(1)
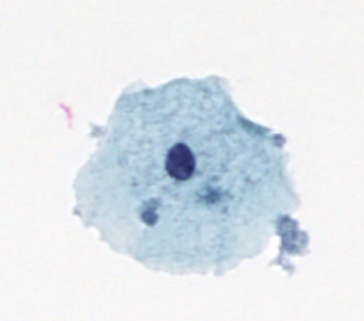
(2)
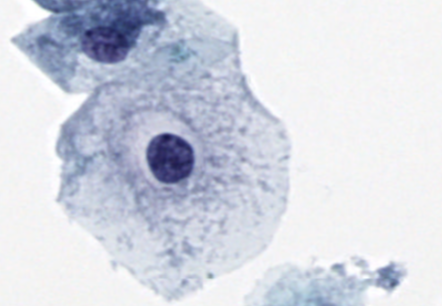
Papanicolaou-stained cervical cytology.
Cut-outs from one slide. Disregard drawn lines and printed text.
Image 1: intermediate squamous cell(s)
Image 2: intermediate squamous cell(s)